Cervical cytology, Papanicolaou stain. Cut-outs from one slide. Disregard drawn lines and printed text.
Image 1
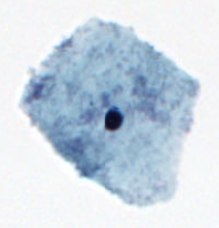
Shift in flora suggestive of bacterial vaginosis. Category: organism.
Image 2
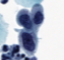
High-grade squamous intraepithelial lesion (HSIL).
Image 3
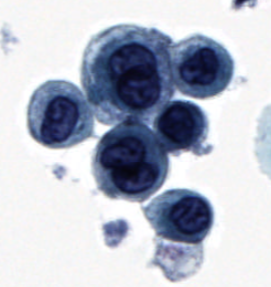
Interpretation: high-grade squamous intraepithelial lesion (HSIL).
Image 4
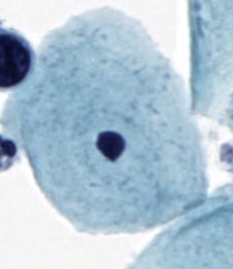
Interpretation: intermediate squamous cell(s).
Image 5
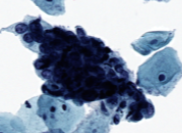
Read as atypical squamous cells, cannot exclude HSIL (ASC-H).
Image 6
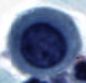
Read as basal cell(s).